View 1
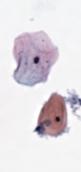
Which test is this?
Pap test, light microscopy.
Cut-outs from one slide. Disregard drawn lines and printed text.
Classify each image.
Interpretation: superficial squamous cell(s).
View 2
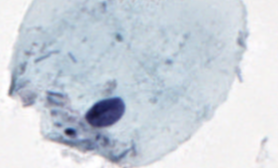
Interpretation: intermediate squamous cell(s).
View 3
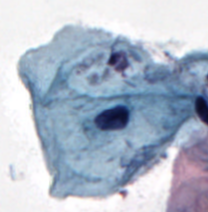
Intermediate squamous cell(s).
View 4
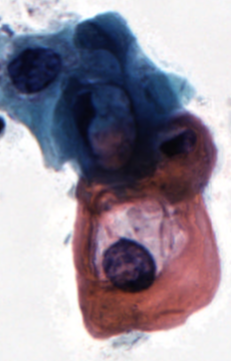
Read as low-grade squamous intraepithelial lesion (LSIL).